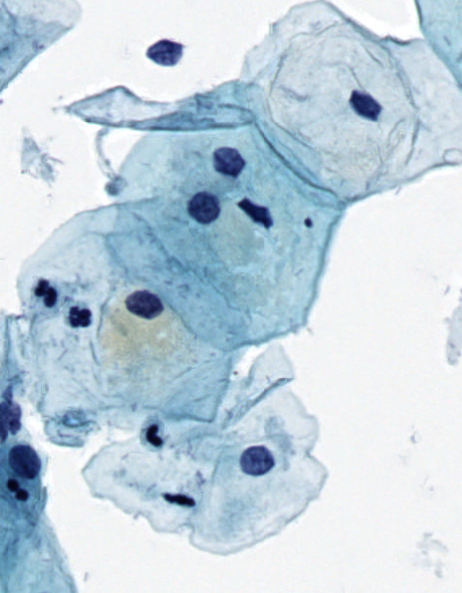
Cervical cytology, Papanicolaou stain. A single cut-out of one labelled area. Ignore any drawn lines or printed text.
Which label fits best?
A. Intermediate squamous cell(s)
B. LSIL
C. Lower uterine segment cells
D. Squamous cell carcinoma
A. Intermediate squamous cell(s)